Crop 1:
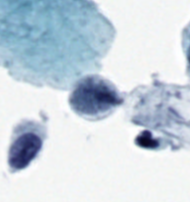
Cervical cytology, Papanicolaou stain.
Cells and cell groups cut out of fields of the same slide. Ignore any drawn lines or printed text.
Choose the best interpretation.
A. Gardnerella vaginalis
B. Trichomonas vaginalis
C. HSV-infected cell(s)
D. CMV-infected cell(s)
B. Trichomonas vaginalis
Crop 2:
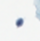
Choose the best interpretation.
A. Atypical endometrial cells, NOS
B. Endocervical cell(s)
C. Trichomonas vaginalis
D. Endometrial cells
C. Trichomonas vaginalis
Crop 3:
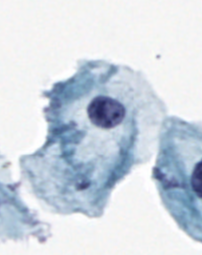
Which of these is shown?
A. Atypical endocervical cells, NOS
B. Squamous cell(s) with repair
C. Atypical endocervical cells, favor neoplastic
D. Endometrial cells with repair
B. Squamous cell(s) with repair